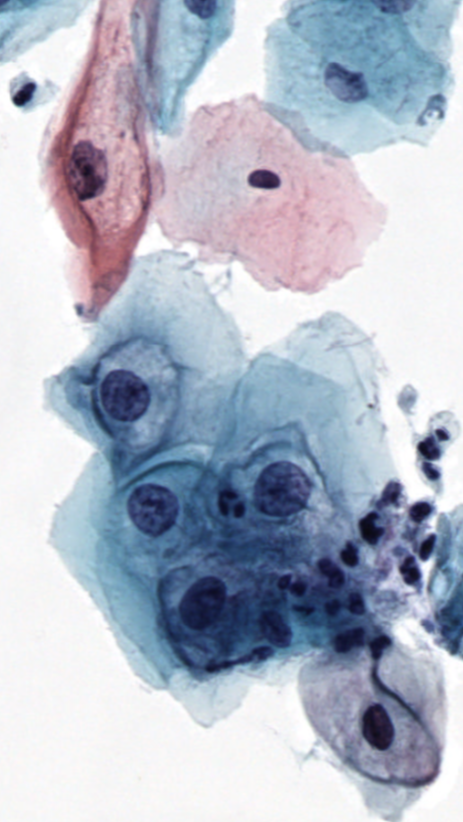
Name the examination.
Pap test, light microscopy.
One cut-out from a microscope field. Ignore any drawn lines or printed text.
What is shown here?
Low-grade squamous intraepithelial lesion (LSIL). Category: epithelial cell abnormality, squamous.